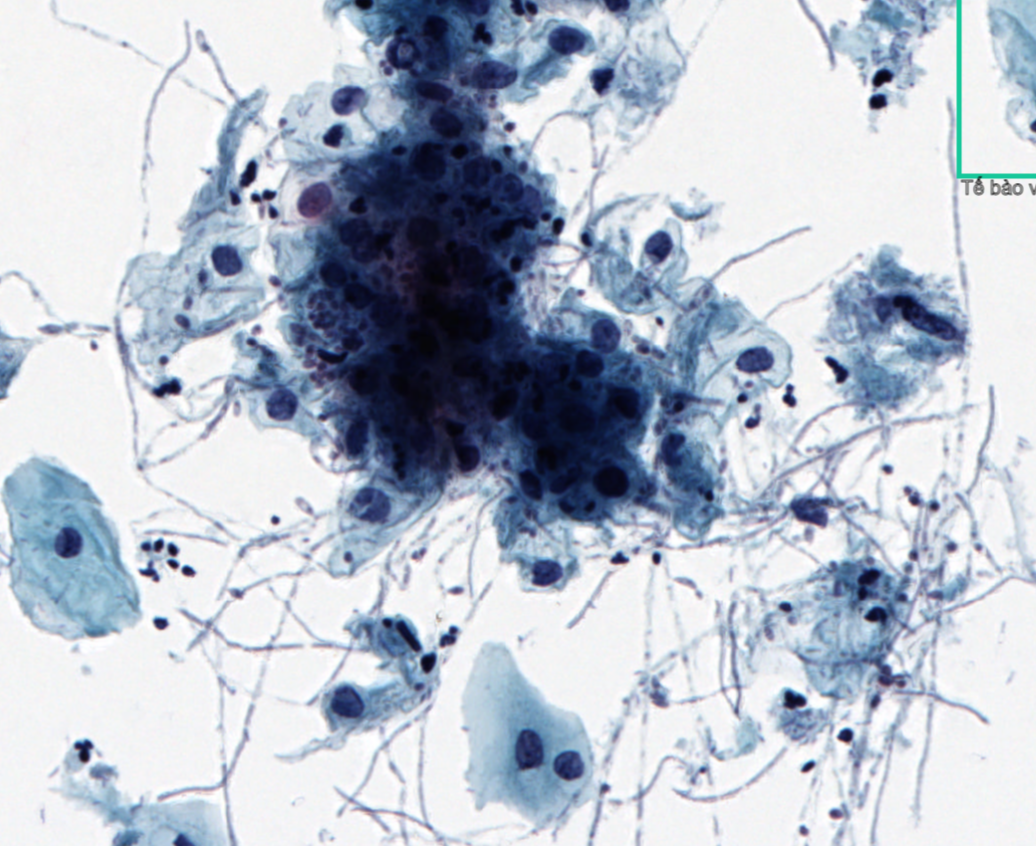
Papanicolaou-stained cervical cytology.
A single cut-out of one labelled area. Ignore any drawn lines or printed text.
This shows Candida spp.